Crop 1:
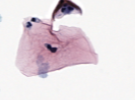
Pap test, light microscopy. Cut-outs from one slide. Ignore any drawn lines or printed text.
Superficial squamous cell(s). Category: normal cellular component.
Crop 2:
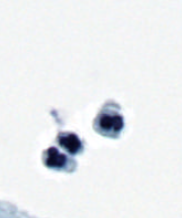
This shows polymorphonuclear neutrophil(s).